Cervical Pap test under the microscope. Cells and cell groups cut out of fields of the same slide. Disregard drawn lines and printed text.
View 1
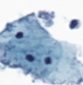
Superficial squamous cell(s). Category: normal cellular component.
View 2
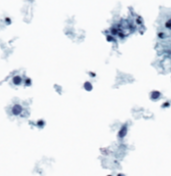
Interpretation: neutrophil(s).
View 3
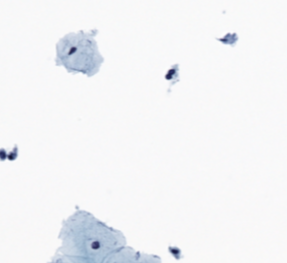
The finding here is superficial squamous cell(s).
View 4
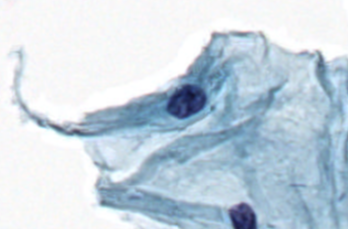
Intermediate squamous cell(s).
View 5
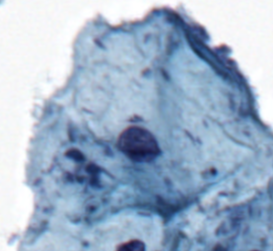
Intermediate squamous cell(s).